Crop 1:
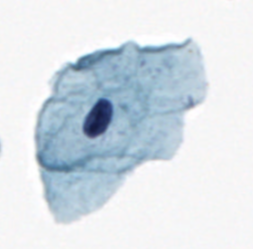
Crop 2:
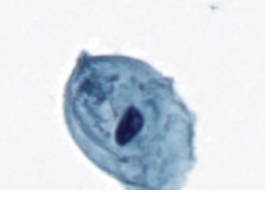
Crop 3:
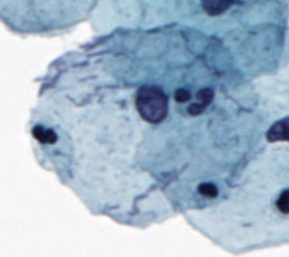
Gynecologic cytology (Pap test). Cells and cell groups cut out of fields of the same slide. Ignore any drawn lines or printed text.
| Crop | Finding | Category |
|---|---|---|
| 1 | intermediate squamous cell(s) | normal cellular component |
| 2 | intermediate squamous cell(s) | normal cellular component |
| 3 | intermediate squamous cell(s) | normal cellular component |